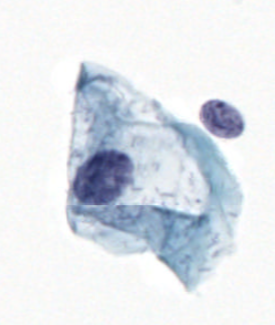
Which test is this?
Cervical cytology, Papanicolaou stain.
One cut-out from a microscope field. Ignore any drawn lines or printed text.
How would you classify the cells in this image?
Seen here: LSIL (category: epithelial cell abnormality, squamous).